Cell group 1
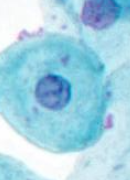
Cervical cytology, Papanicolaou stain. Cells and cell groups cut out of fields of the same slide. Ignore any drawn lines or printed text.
Finding: squamous metaplasia
Category: non-neoplastic finding
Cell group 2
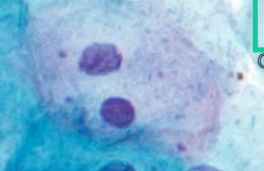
Finding: Gardnerella vaginalis (shift in flora suggestive of bacterial vaginosis)
Category: organism
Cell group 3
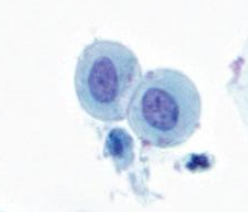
Finding: ASC-H
Category: epithelial cell abnormality, squamous